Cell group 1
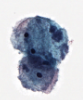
Pap test, light microscopy.
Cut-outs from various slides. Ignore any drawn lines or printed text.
Read as Gardnerella vaginalis (shift in flora suggestive of bacterial vaginosis).
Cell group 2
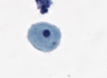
Squamous metaplasia. Category: non-neoplastic finding.
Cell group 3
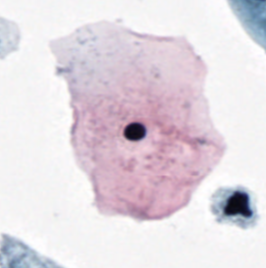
Read as superficial squamous cell(s).
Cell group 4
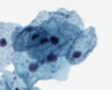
Read as intermediate squamous cell(s).
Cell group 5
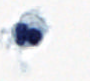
Read as polymorphonuclear neutrophil(s).
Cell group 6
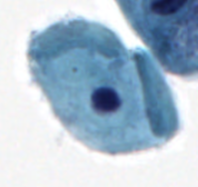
Superficial squamous cell(s). Category: normal cellular component.